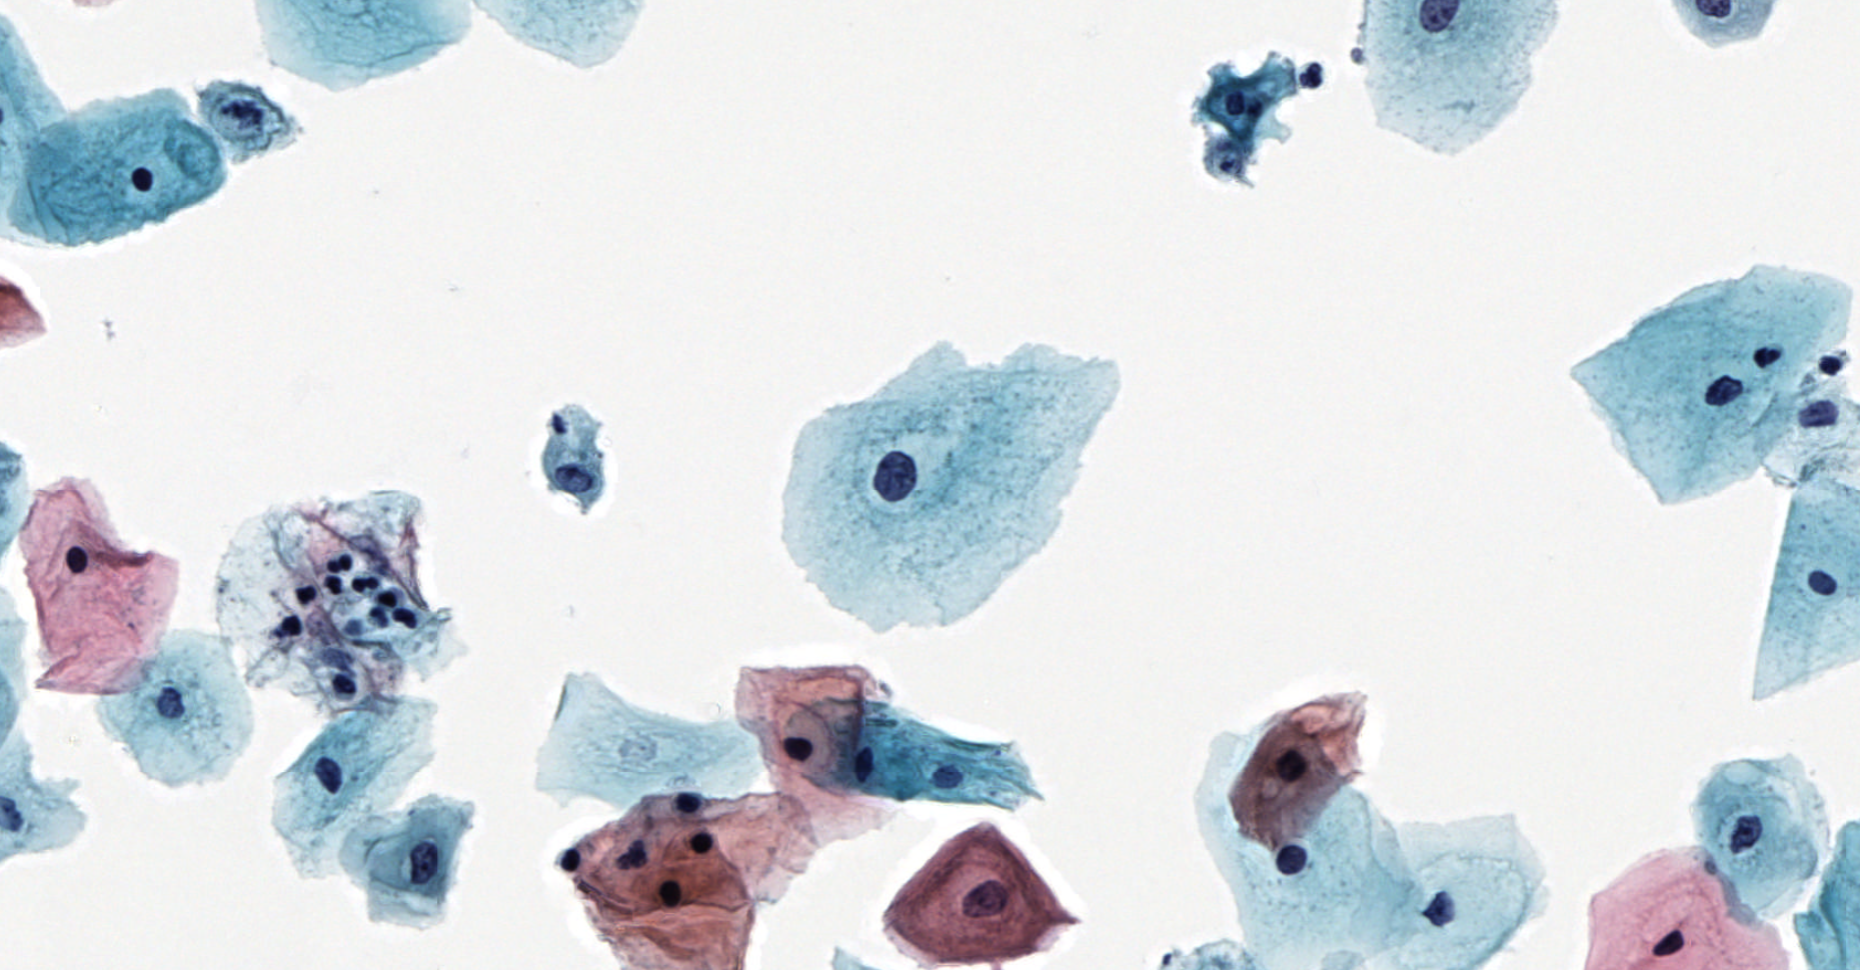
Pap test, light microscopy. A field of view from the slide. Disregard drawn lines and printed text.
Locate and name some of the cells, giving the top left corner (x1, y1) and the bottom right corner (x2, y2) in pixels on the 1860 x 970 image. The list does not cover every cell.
1. Intermediate squamous cell(s): x1=676, y1=269, x2=1192, y2=744